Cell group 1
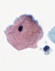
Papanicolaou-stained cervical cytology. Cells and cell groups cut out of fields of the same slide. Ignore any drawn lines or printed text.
Finding: superficial squamous cell(s)
Category: normal cellular component
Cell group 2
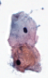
Finding: superficial squamous cell(s)
Category: normal cellular component
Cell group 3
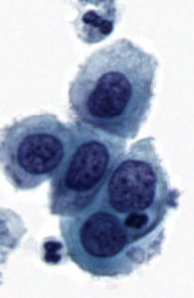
Finding: HSIL
Category: epithelial cell abnormality, squamous
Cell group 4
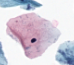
Finding: superficial squamous cell(s)
Category: normal cellular component
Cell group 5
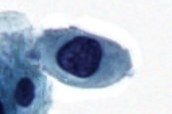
Finding: low-grade squamous intraepithelial lesion (LSIL)
Category: epithelial cell abnormality, squamous